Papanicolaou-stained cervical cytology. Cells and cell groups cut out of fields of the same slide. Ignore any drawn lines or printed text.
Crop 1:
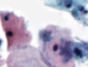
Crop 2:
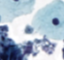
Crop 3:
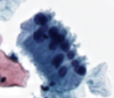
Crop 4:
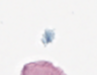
Crop 1: Trichomonas vaginalis
Crop 2: Trichomonas vaginalis
Crop 3: endocervical cell(s)
Crop 4: Trichomonas vaginalis